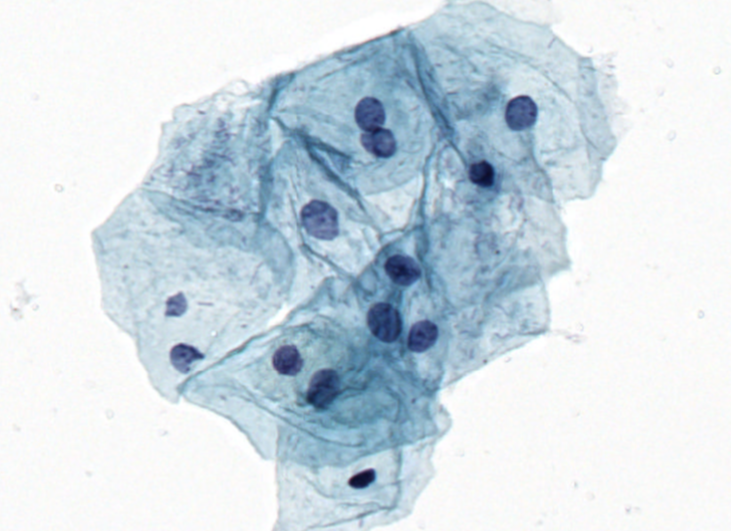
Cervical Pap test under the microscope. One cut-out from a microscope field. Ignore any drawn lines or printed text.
Finding: intermediate squamous cell(s)
Category: normal cellular component